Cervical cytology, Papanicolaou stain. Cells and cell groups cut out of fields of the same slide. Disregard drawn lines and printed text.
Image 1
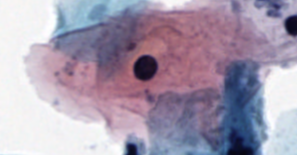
Superficial squamous cell(s). Category: normal cellular component.
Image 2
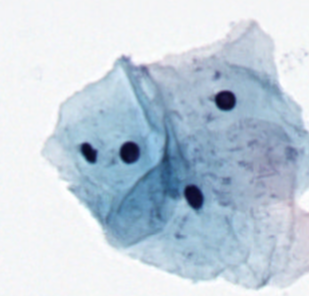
This shows superficial squamous cell(s).
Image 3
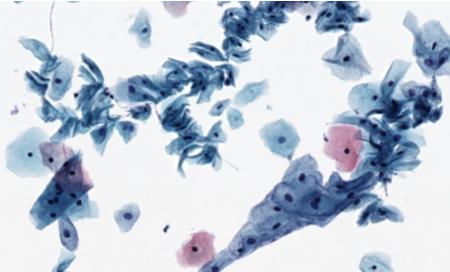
Candida spp. Category: organism.
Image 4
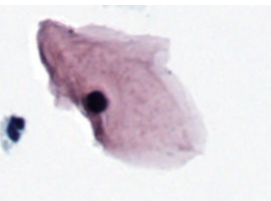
This shows superficial squamous cell(s).
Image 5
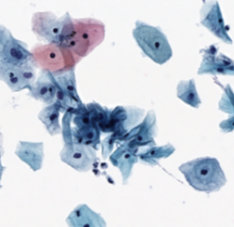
Seen here: Candida spp. (category: organism).